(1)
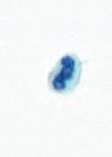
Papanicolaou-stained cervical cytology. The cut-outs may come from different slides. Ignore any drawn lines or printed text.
Finding: polymorphonuclear neutrophil(s)
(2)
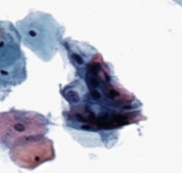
Finding: ASC-US
Category: epithelial cell abnormality, squamous
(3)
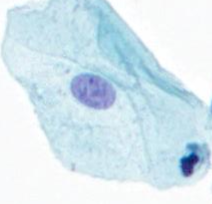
Finding: intermediate squamous cell(s)
Category: normal cellular component
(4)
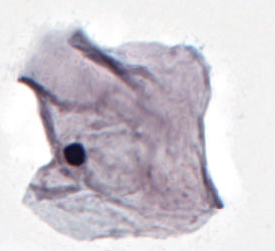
Finding: superficial squamous cell(s)
Category: normal cellular component
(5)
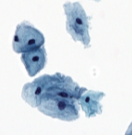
Finding: intermediate squamous cell(s)
Category: normal cellular component
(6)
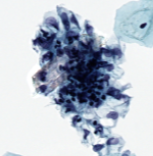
Finding: polymorphonuclear neutrophil(s)
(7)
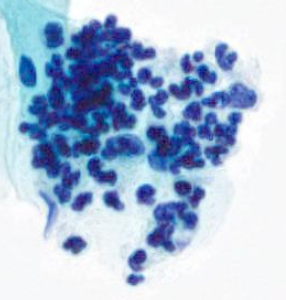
Finding: polymorphonuclear neutrophil(s)
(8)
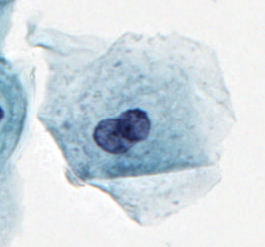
Finding: intermediate squamous cell(s)
Category: normal cellular component